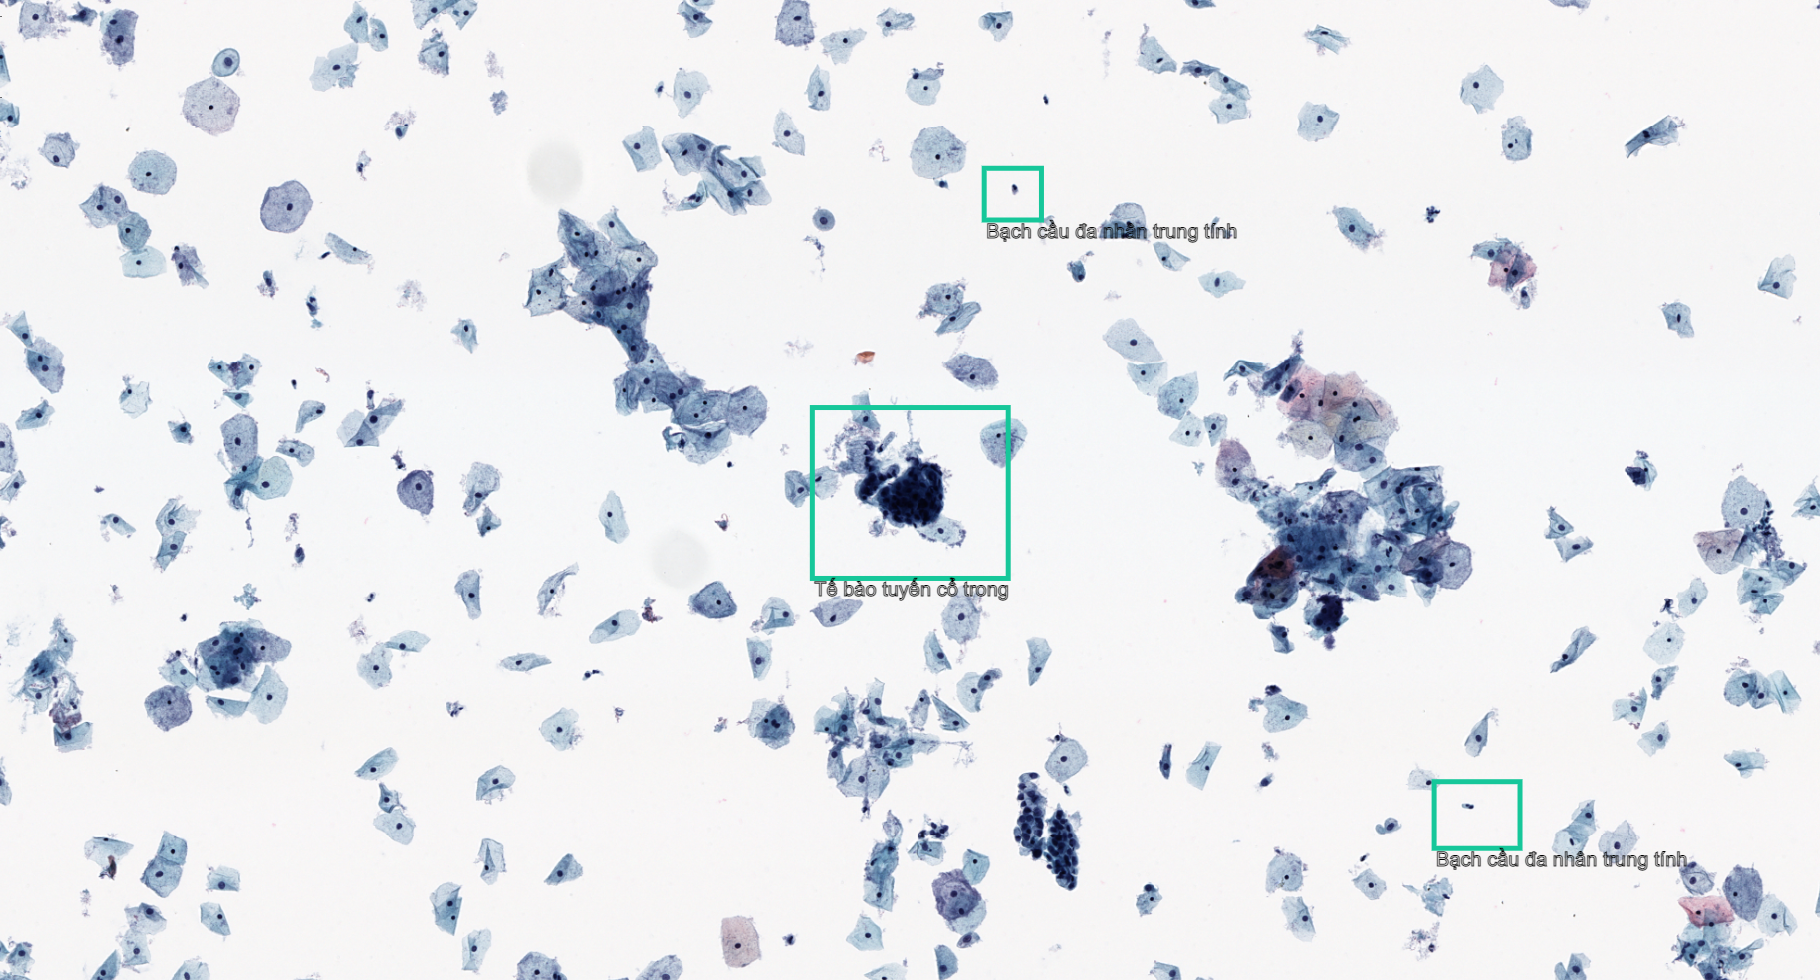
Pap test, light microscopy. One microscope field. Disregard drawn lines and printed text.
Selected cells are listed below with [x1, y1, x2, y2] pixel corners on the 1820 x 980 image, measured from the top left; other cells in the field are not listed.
1. Shift in flora suggestive of bacterial vaginosis: [119, 669, 238, 756]
2. Shift in flora suggestive of bacterial vaginosis: [223, 148, 336, 267]
3. Polymorphonuclear neutrophil(s): [294, 223, 362, 277]
4. Polymorphonuclear neutrophil(s): [331, 576, 412, 640]
5. Shift in flora suggestive of bacterial vaginosis: [377, 460, 449, 529]
6. Polymorphonuclear neutrophil(s): [570, 659, 624, 704]
7. Shift in flora suggestive of bacterial vaginosis: [673, 566, 750, 634]
8. Endocervical glandular cell(s): [812, 408, 1008, 578]
9. Shift in flora suggestive of bacterial vaginosis: [902, 855, 1015, 934]
10. Shift in flora suggestive of bacterial vaginosis: [928, 343, 1004, 396]
11. Polymorphonuclear neutrophil(s): [984, 168, 1041, 220]
12. Polymorphonuclear neutrophil(s): [1237, 724, 1313, 814]
13. Polymorphonuclear neutrophil(s): [1434, 782, 1520, 848]